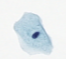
Cervical Pap test under the microscope.
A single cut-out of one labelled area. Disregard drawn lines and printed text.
Finding: superficial squamous cell(s)
Category: normal cellular component